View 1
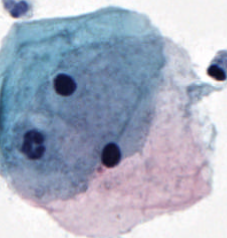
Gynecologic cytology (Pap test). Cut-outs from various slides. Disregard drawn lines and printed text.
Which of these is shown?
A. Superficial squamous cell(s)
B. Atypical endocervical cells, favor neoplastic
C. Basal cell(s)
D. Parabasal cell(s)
A. Superficial squamous cell(s)
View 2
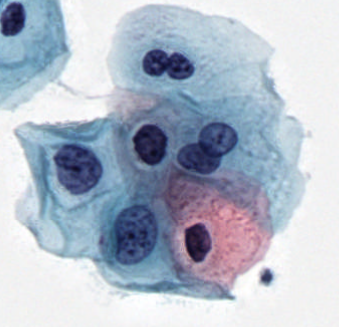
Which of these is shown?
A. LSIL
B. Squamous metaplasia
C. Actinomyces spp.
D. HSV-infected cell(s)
A. LSIL
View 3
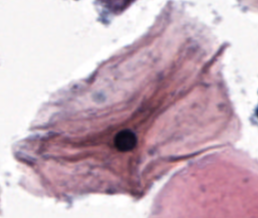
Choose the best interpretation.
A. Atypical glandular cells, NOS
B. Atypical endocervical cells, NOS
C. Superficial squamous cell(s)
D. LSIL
C. Superficial squamous cell(s)